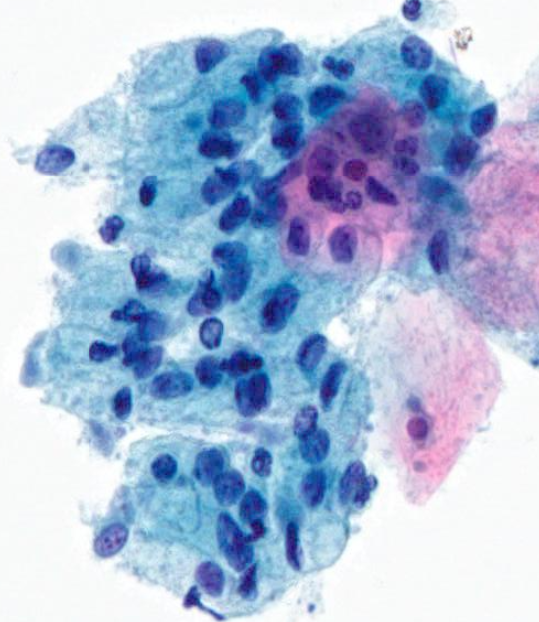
Cervical cytology, Papanicolaou stain.
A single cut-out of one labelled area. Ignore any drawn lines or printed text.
This shows endocervical cell(s).